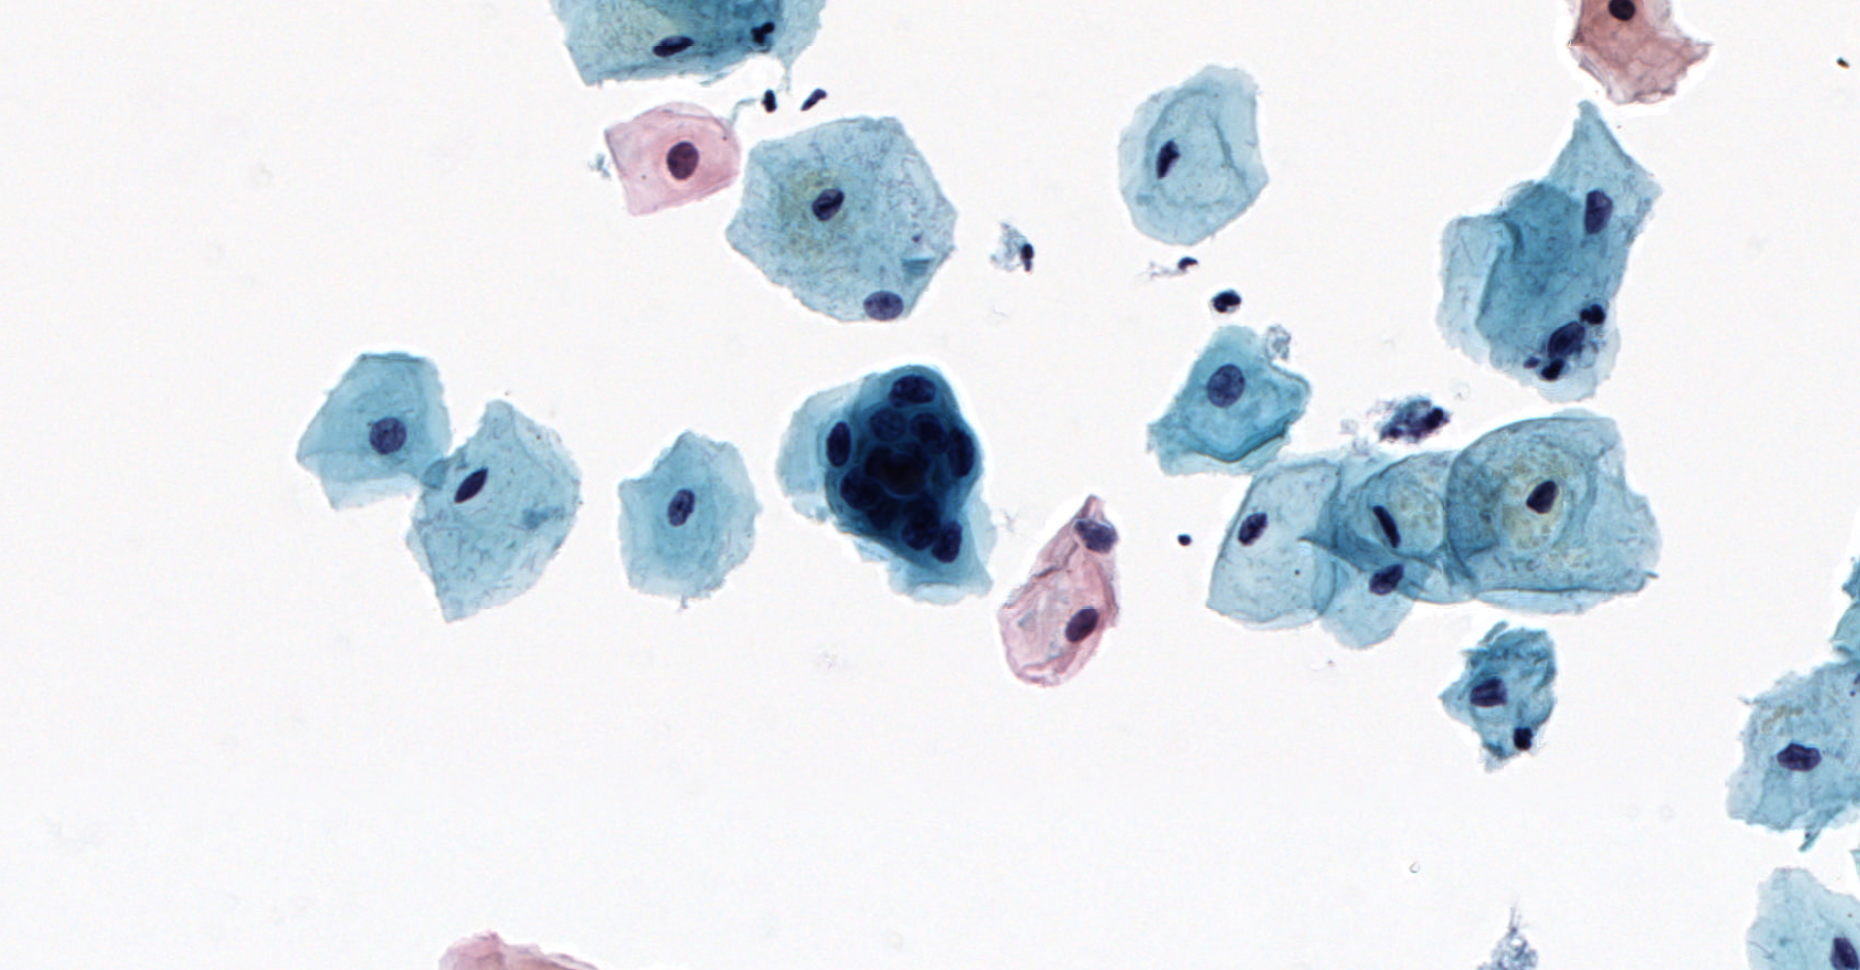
Cervical cytology, Papanicolaou stain.
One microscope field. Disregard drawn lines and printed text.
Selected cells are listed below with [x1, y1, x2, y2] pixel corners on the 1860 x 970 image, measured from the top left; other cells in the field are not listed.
- [234, 311, 463, 528]: intermediate squamous cell(s)
- [575, 80, 750, 219]: intermediate squamous cell(s)
- [712, 342, 1139, 630]: atypical squamous cells of undetermined significance (ASC-US)
- [1042, 12, 1399, 259]: superficial squamous cell(s)
- [1139, 318, 1351, 508]: intermediate squamous cell(s)
- [1427, 77, 1744, 394]: intermediate squamous cell(s)
- [1440, 416, 1694, 626]: superficial squamous cell(s)